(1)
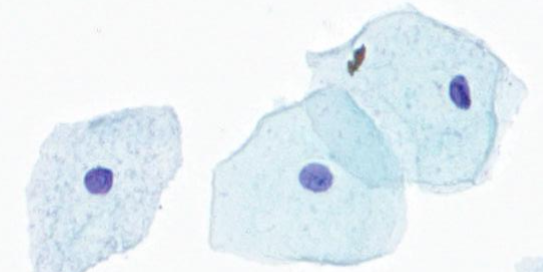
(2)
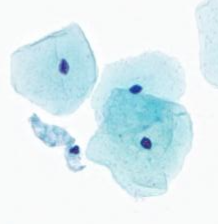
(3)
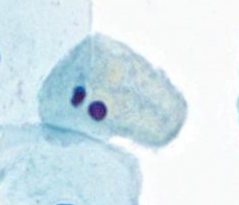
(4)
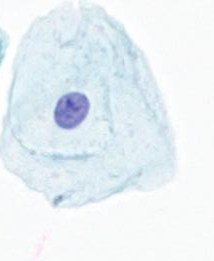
Cervical cytology, Papanicolaou stain.
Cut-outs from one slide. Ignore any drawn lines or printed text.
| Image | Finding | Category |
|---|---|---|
| 1 | intermediate squamous cell(s) | normal cellular component |
| 2 | superficial squamous cell(s) | normal cellular component |
| 3 | superficial squamous cell(s) | normal cellular component |
| 4 | intermediate squamous cell(s) | normal cellular component |